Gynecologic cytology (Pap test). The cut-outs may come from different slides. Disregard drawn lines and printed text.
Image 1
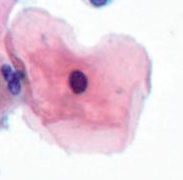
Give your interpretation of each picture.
Read as superficial squamous cell(s).
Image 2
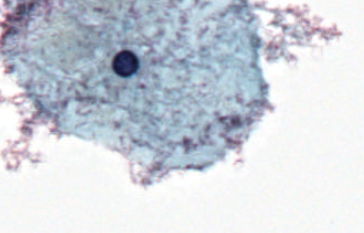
Intermediate squamous cell(s).
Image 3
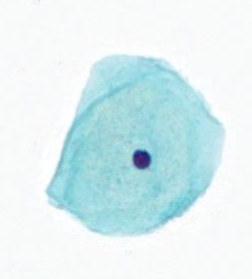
The finding here is superficial squamous cell(s).
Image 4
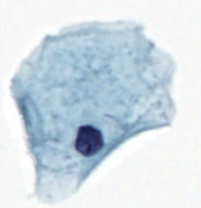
The finding here is intermediate squamous cell(s).